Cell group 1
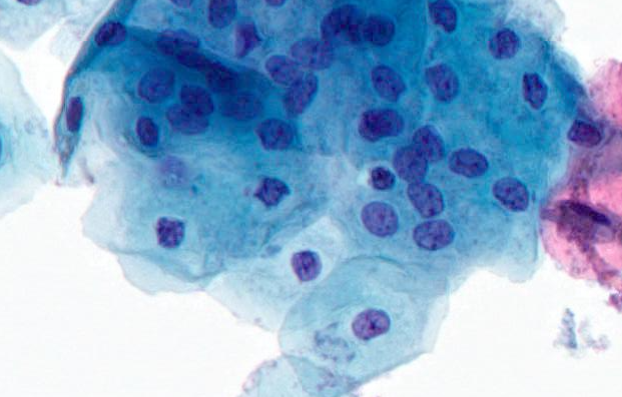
Cervical Pap test under the microscope.
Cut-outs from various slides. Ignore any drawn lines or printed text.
Finding: ASC-US
Category: epithelial cell abnormality, squamous
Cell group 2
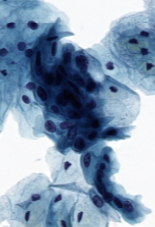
Finding: ASC-US
Category: epithelial cell abnormality, squamous
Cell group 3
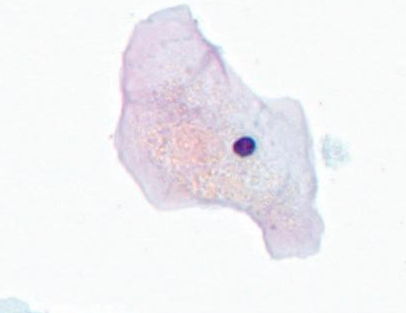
Finding: superficial squamous cell(s)
Category: normal cellular component